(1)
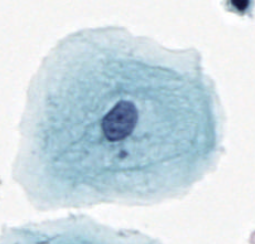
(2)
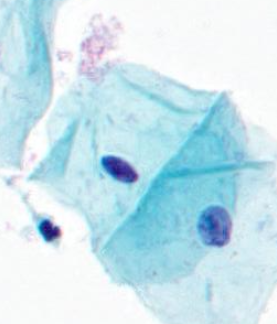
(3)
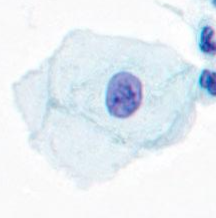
Cervical cytology, Papanicolaou stain.
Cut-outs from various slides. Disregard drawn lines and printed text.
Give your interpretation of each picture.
Image 1: intermediate squamous cell(s)
Image 2: superficial squamous cell(s)
Image 3: intermediate squamous cell(s)